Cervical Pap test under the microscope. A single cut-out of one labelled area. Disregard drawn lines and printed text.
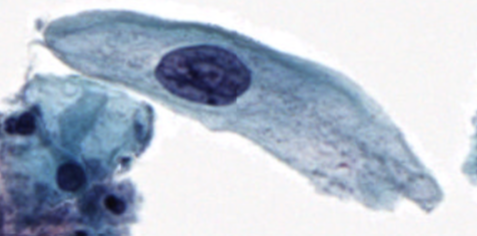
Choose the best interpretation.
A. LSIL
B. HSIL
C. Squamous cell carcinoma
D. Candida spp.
A. LSIL